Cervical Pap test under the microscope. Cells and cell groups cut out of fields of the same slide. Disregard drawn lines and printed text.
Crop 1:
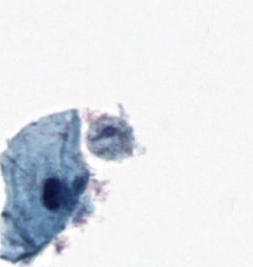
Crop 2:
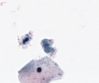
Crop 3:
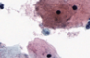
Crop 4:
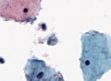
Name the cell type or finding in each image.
Crop 1: Trichomonas vaginalis
Crop 2: Trichomonas vaginalis
Crop 3: Trichomonas vaginalis
Crop 4: Trichomonas vaginalis